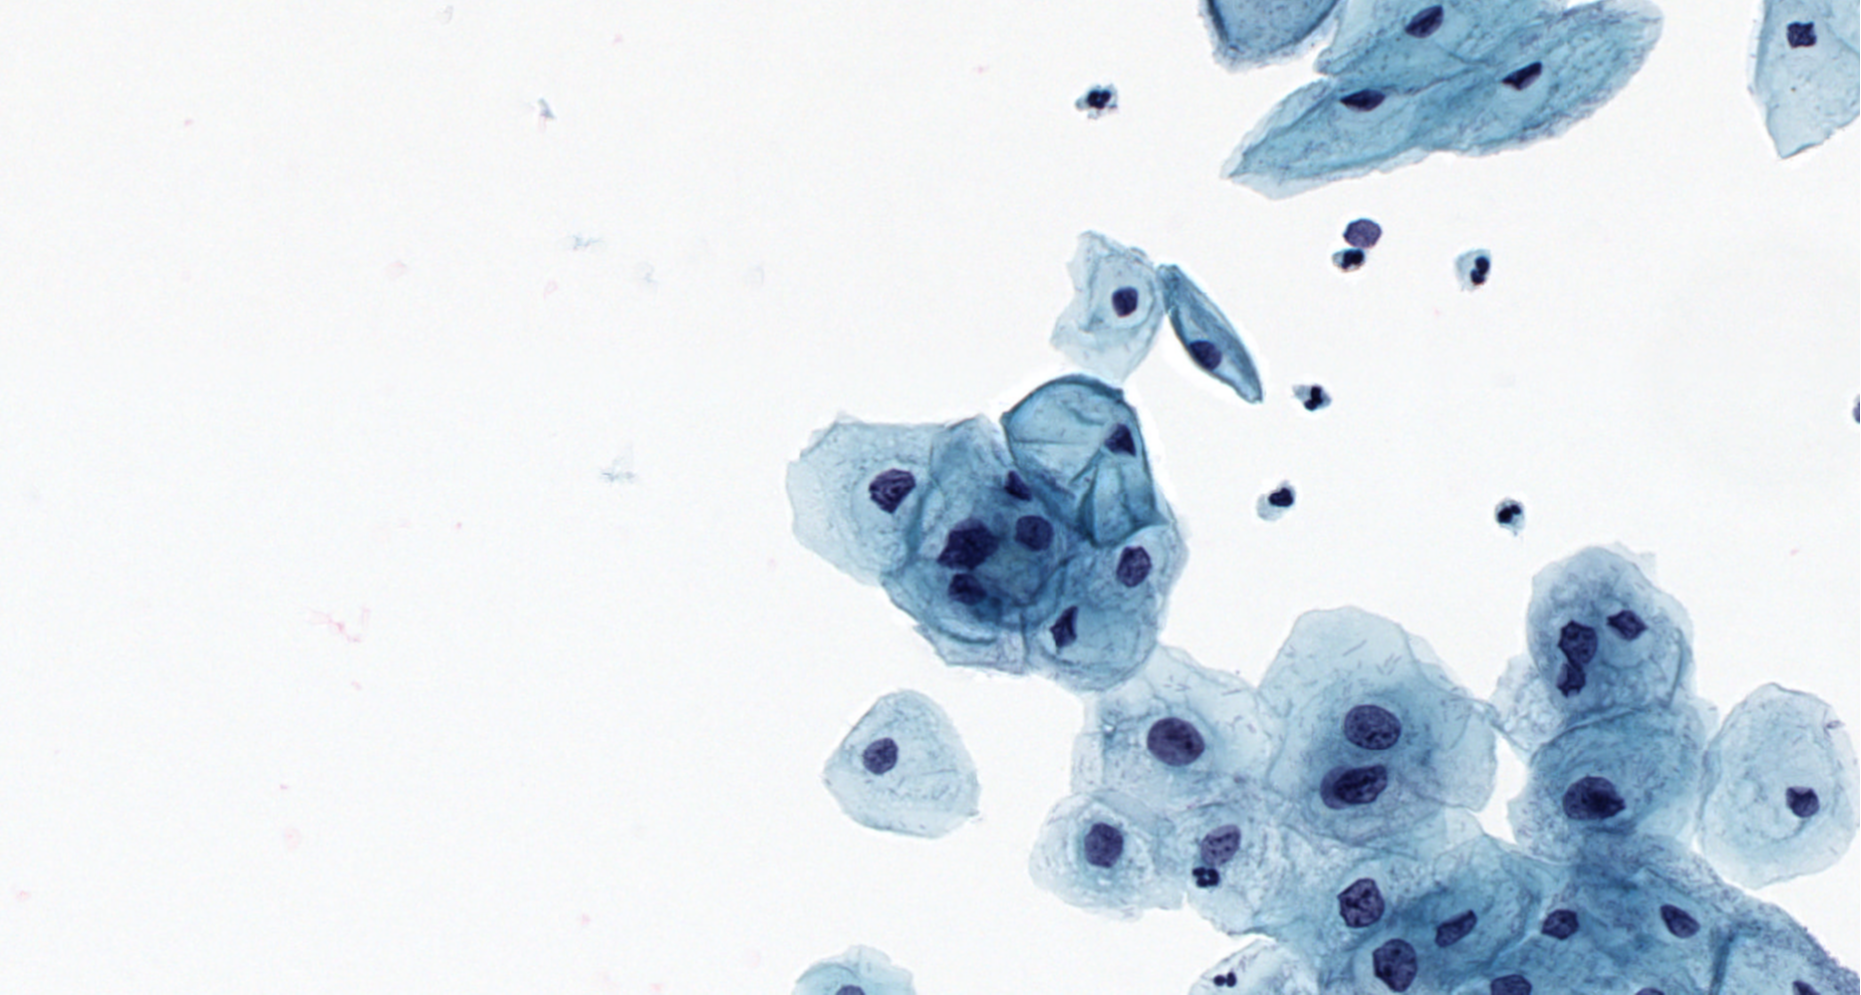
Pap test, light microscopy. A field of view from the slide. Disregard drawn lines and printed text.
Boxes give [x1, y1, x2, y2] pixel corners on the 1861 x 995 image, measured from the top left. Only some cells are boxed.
- [686, 350, 1224, 724]: intermediate squamous cell(s)
- [813, 695, 984, 857]: intermediate squamous cell(s)
- [1019, 547, 1835, 995]: intermediate squamous cell(s)